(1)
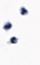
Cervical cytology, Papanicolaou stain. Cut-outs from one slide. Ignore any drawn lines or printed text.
Interpretation: neutrophil(s).
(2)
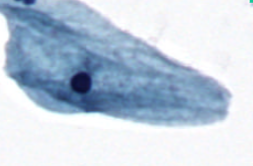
Superficial squamous cell(s).
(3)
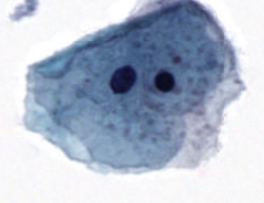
Interpretation: intermediate squamous cell(s).
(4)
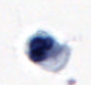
This shows neutrophil(s).